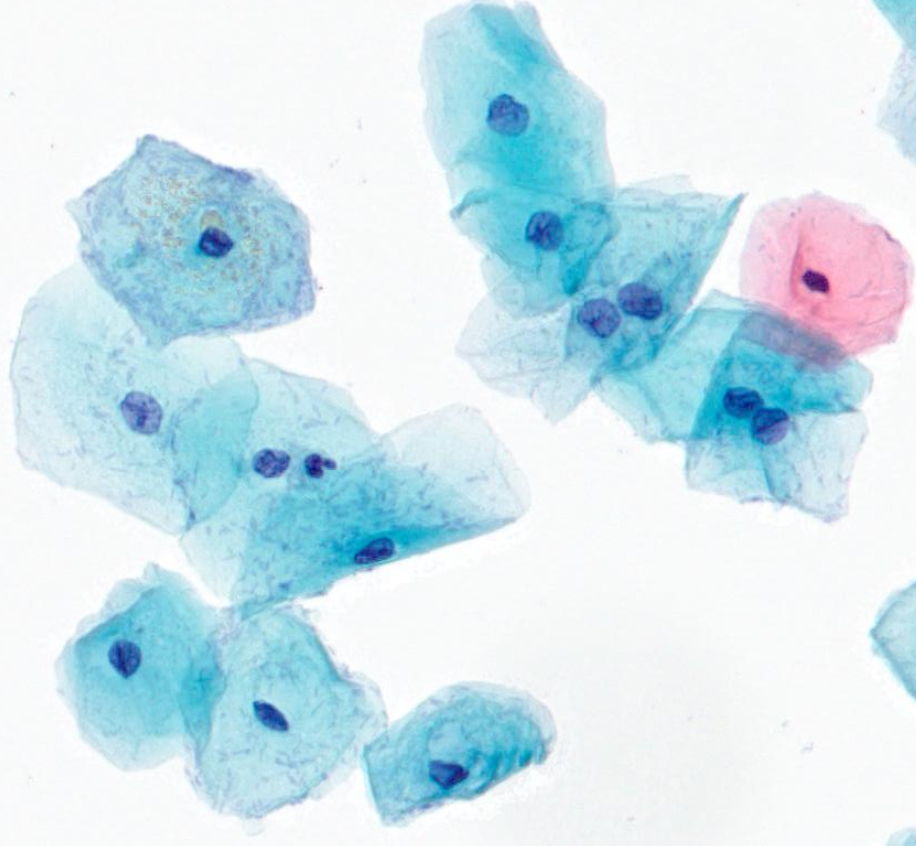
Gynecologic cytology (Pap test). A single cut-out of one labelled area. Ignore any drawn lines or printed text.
Finding: intermediate squamous cell(s)
Category: normal cellular component